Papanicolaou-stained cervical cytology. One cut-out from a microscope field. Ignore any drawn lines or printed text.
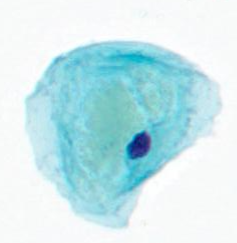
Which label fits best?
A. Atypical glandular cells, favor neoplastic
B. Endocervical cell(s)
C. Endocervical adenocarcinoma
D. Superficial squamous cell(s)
D. Superficial squamous cell(s)